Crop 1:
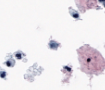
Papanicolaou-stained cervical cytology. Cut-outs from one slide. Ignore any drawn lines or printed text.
{"finding": "Trichomonas vaginalis", "category": "organism"}
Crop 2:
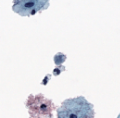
{"finding": "Trichomonas vaginalis", "category": "organism"}
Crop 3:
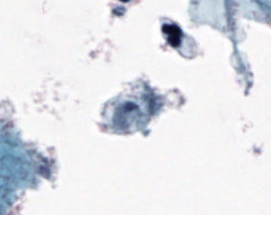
{"finding": "Trichomonas vaginalis", "category": "organism"}
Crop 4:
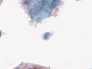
{"finding": "Trichomonas vaginalis", "category": "organism"}